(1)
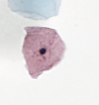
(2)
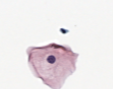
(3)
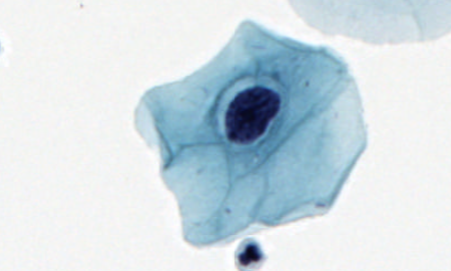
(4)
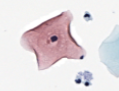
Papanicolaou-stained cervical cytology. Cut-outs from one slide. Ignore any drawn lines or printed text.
Image 1: superficial squamous cell(s)
Image 2: superficial squamous cell(s)
Image 3: atypical squamous cells of undetermined significance (ASC-US)
Image 4: superficial squamous cell(s)